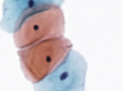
Cervical cytology, Papanicolaou stain.
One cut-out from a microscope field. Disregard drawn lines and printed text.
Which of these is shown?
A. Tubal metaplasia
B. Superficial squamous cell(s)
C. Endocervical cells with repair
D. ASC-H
B. Superficial squamous cell(s)